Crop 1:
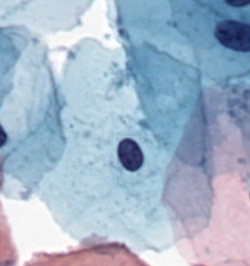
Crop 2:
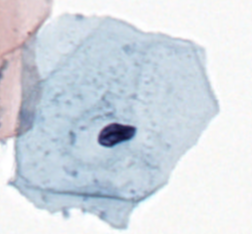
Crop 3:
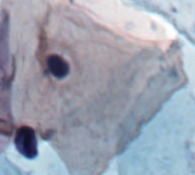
Pap test, light microscopy.
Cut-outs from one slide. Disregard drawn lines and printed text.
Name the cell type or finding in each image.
Crop 1: intermediate squamous cell(s)
Crop 2: superficial squamous cell(s)
Crop 3: superficial squamous cell(s)